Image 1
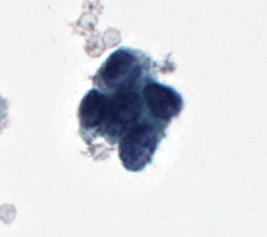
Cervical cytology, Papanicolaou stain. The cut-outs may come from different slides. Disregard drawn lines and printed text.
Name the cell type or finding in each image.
The finding here is atypical glandular cells, not otherwise specified (AGC-NOS).
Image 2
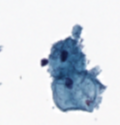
Seen here: Gardnerella vaginalis (shift in flora suggestive of bacterial vaginosis) (category: organism).